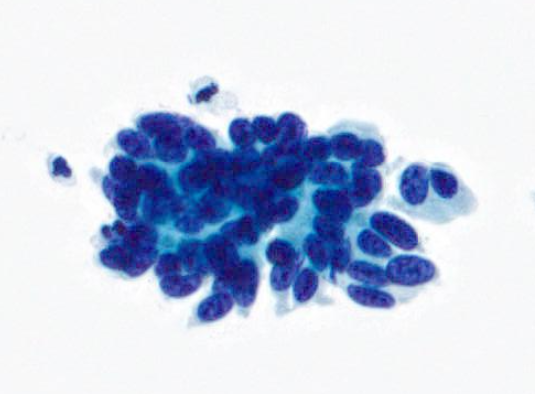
Papanicolaou-stained cervical cytology.
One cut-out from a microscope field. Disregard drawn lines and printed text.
Read as atypical endocervical cells, favor neoplastic.